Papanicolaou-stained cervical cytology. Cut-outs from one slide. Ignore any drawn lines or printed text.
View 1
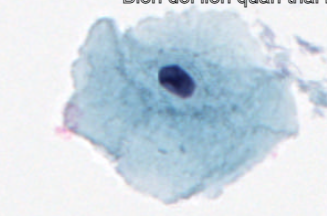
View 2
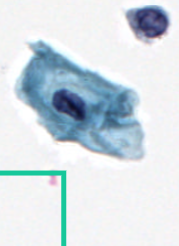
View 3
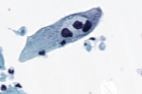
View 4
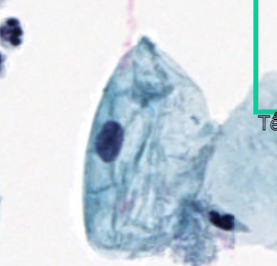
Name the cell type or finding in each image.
View 1: intermediate squamous cell(s)
View 2: intermediate squamous cell(s)
View 3: ASC-H
View 4: intermediate squamous cell(s)